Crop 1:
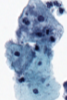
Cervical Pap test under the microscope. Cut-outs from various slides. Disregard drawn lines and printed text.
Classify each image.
Gardnerella vaginalis (shift in flora suggestive of bacterial vaginosis). Category: organism.
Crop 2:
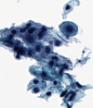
Interpretation: parabasal cell(s).
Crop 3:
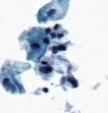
Read as neutrophil(s).
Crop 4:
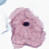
Read as superficial squamous cell(s).
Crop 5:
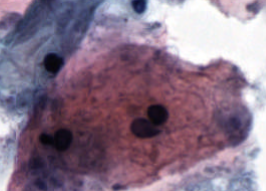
Superficial squamous cell(s).